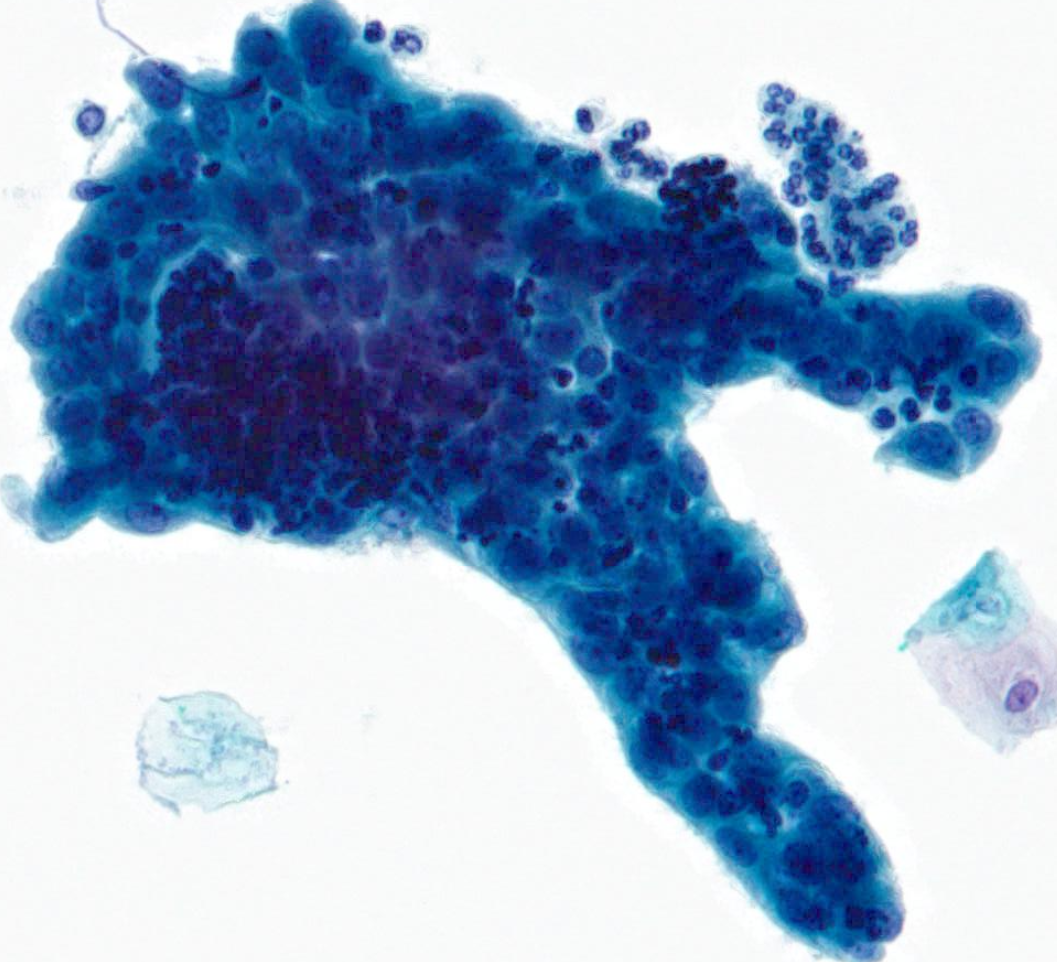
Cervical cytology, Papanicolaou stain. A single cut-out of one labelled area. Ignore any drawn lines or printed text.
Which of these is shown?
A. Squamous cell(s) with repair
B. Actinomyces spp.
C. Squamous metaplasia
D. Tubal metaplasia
C. Squamous metaplasia